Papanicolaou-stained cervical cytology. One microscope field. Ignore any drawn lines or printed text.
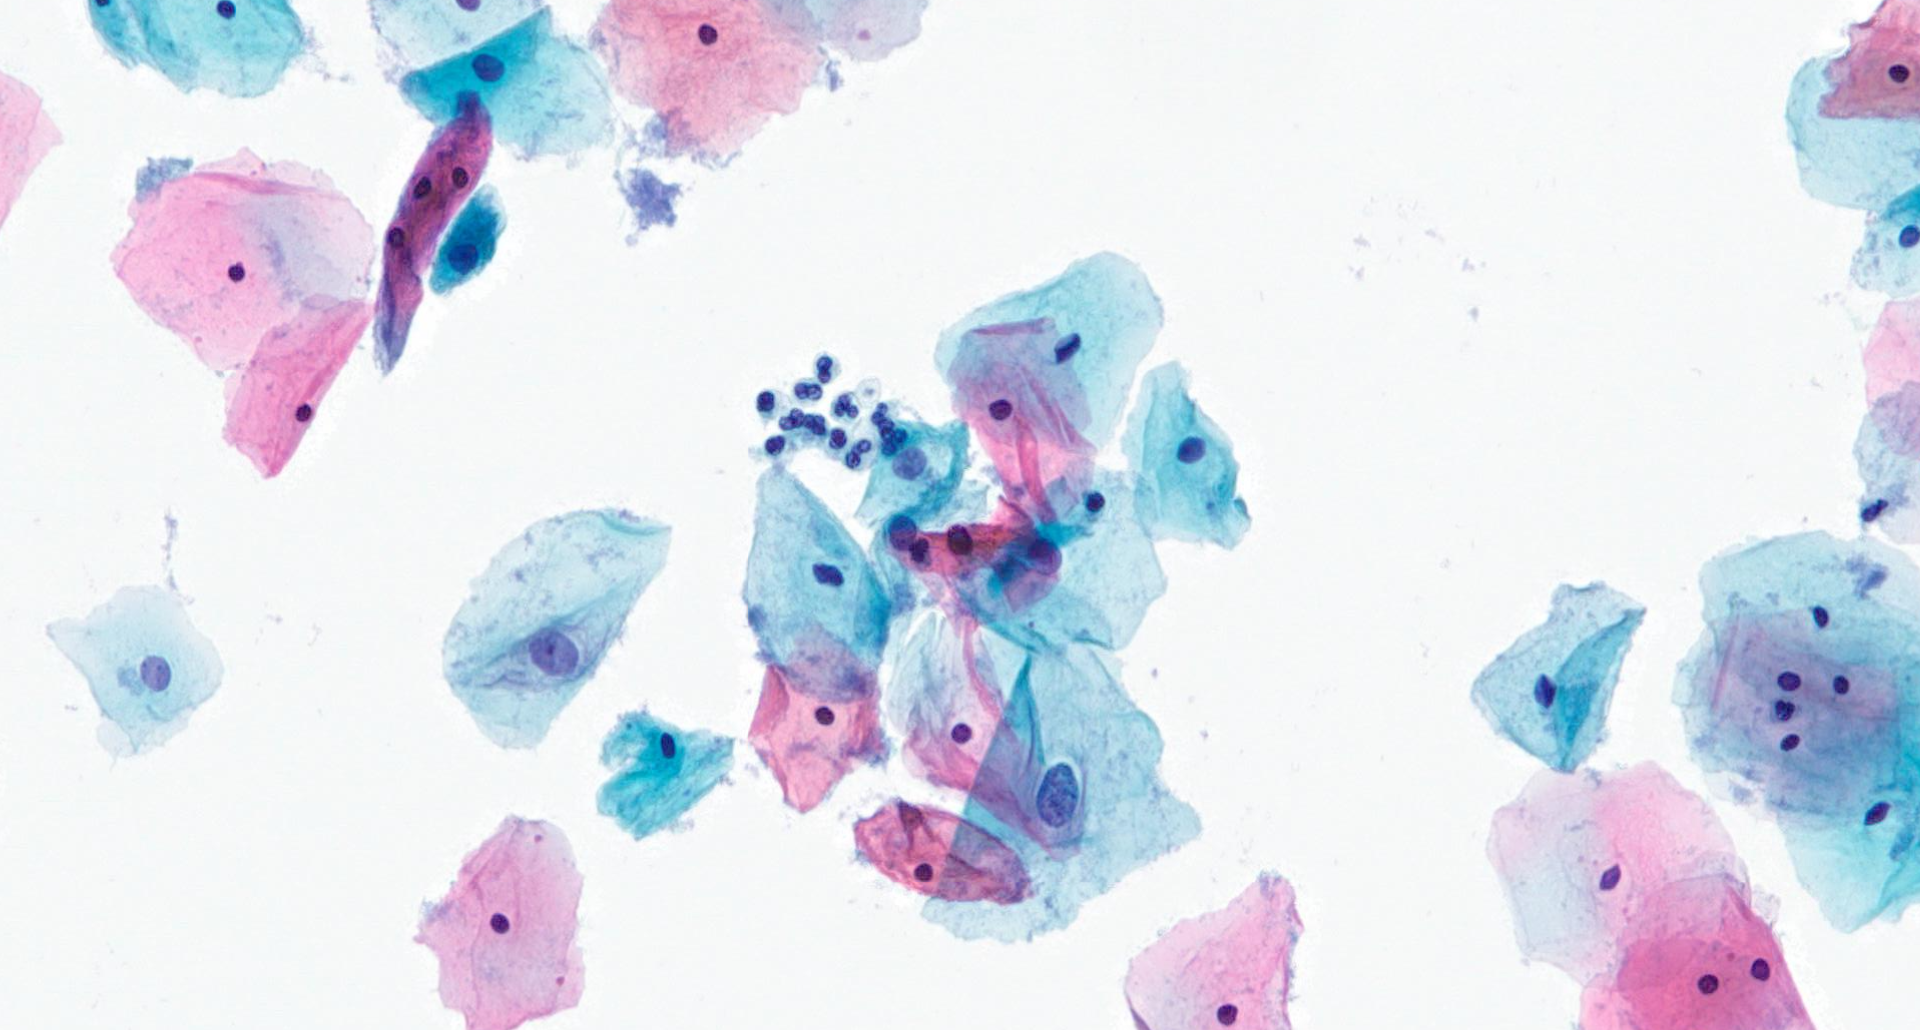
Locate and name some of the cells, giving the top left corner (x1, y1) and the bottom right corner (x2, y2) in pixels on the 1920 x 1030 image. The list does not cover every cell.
Intermediate squamous cell(s) at x1=20, y1=570, x2=257, y2=767
Superficial squamous cell(s) at x1=79, y1=139, x2=399, y2=523
Superficial squamous cell(s) at x1=397, y1=812, x2=600, y2=1030
Squamous metaplasia at x1=410, y1=171, x2=528, y2=347
Intermediate squamous cell(s) at x1=426, y1=496, x2=677, y2=760
Intermediate squamous cell(s) at x1=893, y1=620, x2=1227, y2=961
Superficial squamous cell(s) at x1=1446, y1=545, x2=1665, y2=800